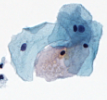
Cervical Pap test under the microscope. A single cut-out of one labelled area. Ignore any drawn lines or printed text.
Finding: superficial squamous cell(s)
Category: normal cellular component